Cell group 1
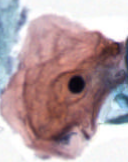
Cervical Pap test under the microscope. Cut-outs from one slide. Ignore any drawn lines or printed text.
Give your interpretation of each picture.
The finding here is superficial squamous cell(s).
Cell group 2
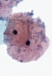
Read as superficial squamous cell(s).
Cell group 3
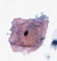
The finding here is superficial squamous cell(s).
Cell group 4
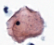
Superficial squamous cell(s). Category: normal cellular component.
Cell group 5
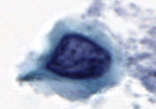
Seen here: HSIL (category: epithelial cell abnormality, squamous).
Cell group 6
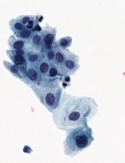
The finding here is LSIL.
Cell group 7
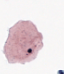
This shows superficial squamous cell(s).
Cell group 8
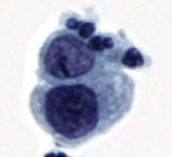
Read as atypical squamous cells, cannot exclude HSIL (ASC-H).